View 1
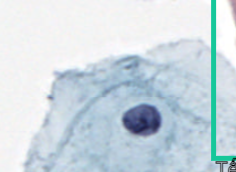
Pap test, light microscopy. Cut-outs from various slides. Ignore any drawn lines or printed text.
This shows intermediate squamous cell(s).
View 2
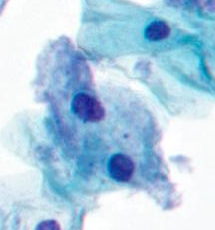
The finding here is Gardnerella vaginalis.
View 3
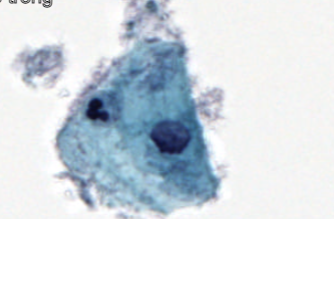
Intermediate squamous cell(s).
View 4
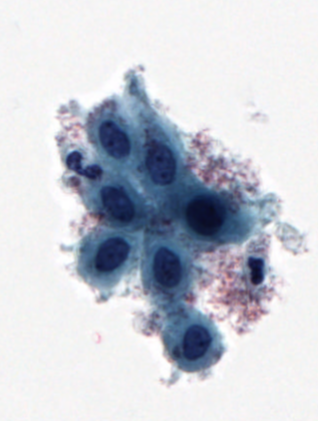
Read as parabasal cell(s).